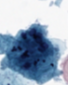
Cervical Pap test under the microscope.
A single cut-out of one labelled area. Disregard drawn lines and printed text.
The finding here is squamous metaplasia.